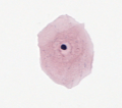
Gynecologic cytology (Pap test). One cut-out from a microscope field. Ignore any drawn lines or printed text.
Seen here: superficial squamous cell(s) (category: normal cellular component).